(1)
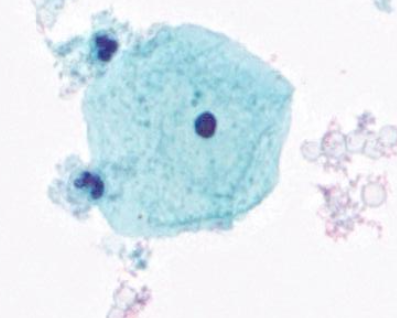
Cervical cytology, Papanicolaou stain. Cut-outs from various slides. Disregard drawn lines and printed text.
Superficial squamous cell(s).
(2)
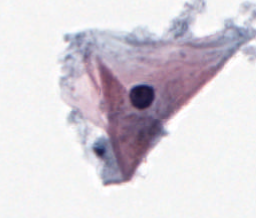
Superficial squamous cell(s).
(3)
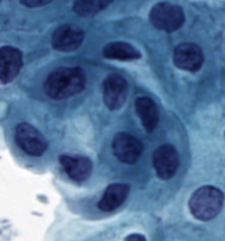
The finding here is squamous metaplasia.
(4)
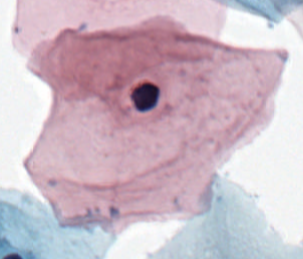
Seen here: superficial squamous cell(s) (category: normal cellular component).
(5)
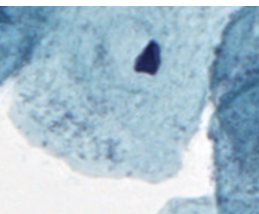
This shows superficial squamous cell(s).